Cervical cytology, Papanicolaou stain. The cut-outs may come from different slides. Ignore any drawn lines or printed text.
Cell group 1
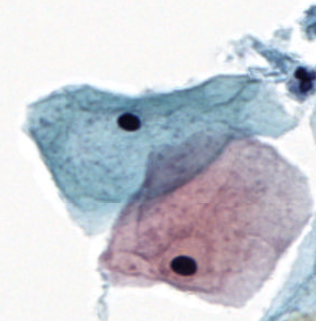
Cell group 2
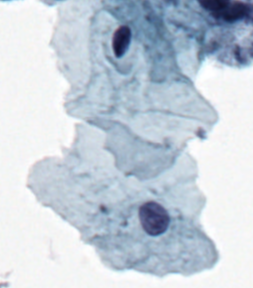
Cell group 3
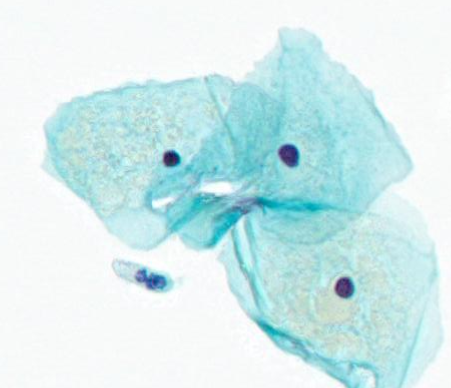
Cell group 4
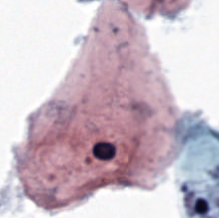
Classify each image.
Cell group 1: superficial squamous cell(s)
Cell group 2: intermediate squamous cell(s)
Cell group 3: superficial squamous cell(s)
Cell group 4: superficial squamous cell(s)